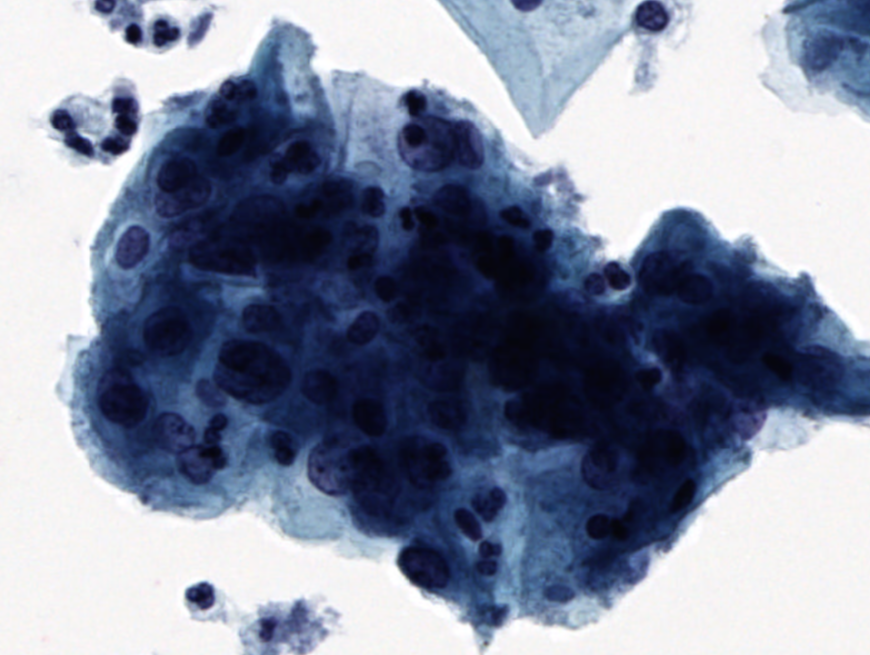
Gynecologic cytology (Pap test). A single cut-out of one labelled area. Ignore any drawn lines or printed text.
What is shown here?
Interpretation: atypical squamous cells, cannot exclude HSIL (ASC-H).